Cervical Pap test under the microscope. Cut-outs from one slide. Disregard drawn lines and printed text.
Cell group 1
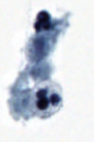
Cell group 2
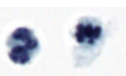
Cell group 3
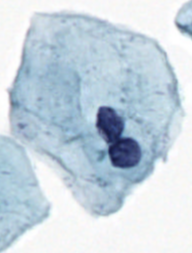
Cell group 1: polymorphonuclear neutrophil(s)
Cell group 2: polymorphonuclear neutrophil(s)
Cell group 3: intermediate squamous cell(s)